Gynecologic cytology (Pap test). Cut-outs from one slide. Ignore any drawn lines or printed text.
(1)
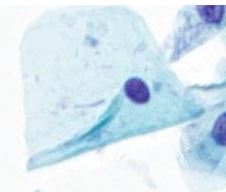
{"finding": "ASC-US", "category": "epithelial cell abnormality, squamous"}
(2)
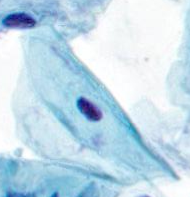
{"finding": "ASC-US", "category": "epithelial cell abnormality, squamous"}
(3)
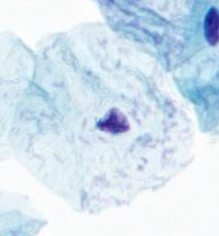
{"finding": "ASC-US", "category": "epithelial cell abnormality, squamous"}
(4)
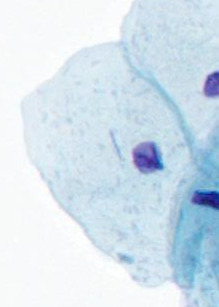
{"finding": "superficial squamous cell(s)", "category": "normal cellular component"}
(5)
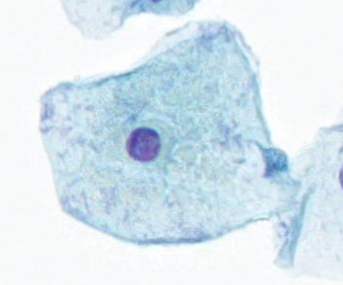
{"finding": "intermediate squamous cell(s)", "category": "normal cellular component"}